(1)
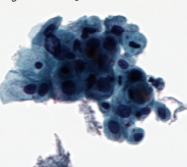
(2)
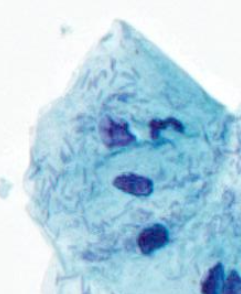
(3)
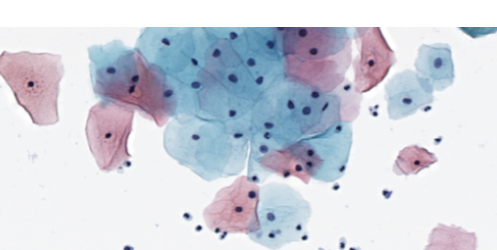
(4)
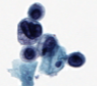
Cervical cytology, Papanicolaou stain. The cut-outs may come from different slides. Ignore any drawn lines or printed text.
Image 1: HSIL
Image 2: superficial squamous cell(s)
Image 3: intermediate squamous cell(s)
Image 4: HSIL